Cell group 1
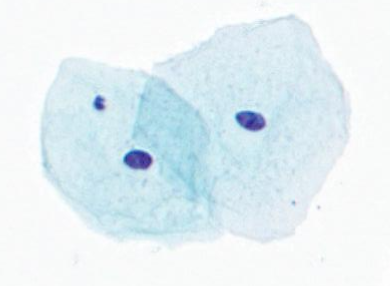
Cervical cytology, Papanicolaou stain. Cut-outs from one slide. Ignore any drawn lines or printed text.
{"finding": "intermediate squamous cell(s)", "category": "normal cellular component"}
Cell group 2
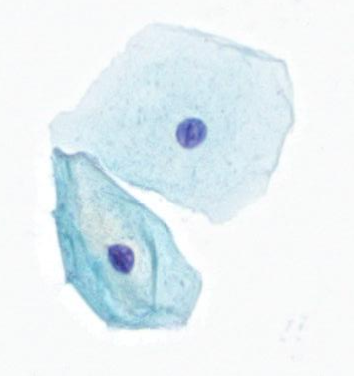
{"finding": "intermediate squamous cell(s)", "category": "normal cellular component"}
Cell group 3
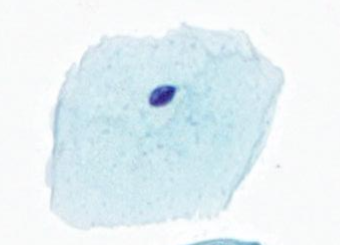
{"finding": "superficial squamous cell(s)", "category": "normal cellular component"}